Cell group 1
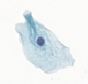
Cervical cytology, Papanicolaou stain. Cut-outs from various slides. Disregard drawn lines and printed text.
Interpretation: superficial squamous cell(s).
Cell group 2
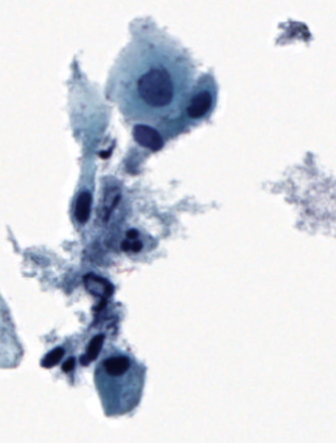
This shows squamous metaplasia.
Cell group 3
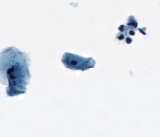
Intermediate squamous cell(s). Category: normal cellular component.
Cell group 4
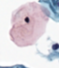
Superficial squamous cell(s). Category: normal cellular component.
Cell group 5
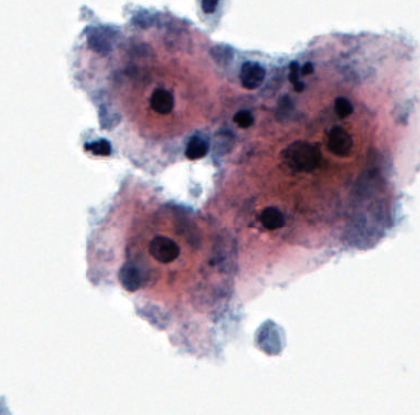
Shift in flora suggestive of bacterial vaginosis. Category: organism.